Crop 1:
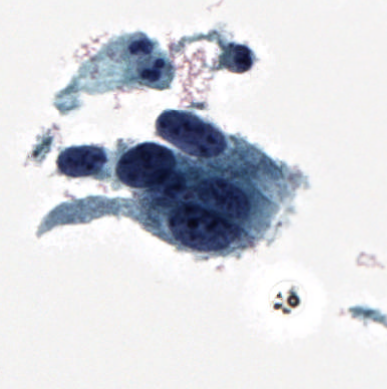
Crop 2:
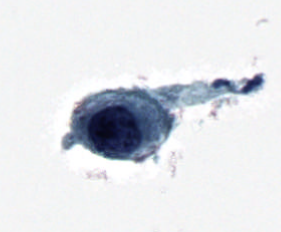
Gynecologic cytology (Pap test).
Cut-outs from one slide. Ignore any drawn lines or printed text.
Crop 1: high-grade squamous intraepithelial lesion (HSIL)
Crop 2: high-grade squamous intraepithelial lesion (HSIL)